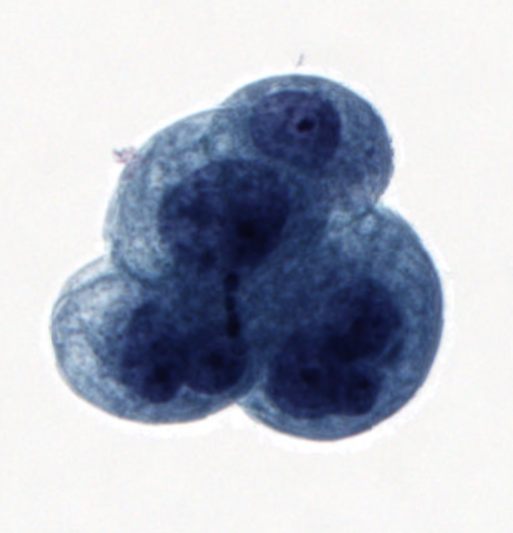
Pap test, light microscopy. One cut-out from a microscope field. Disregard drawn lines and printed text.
{"finding": "atypical glandular cells, favor neoplastic", "category": "epithelial cell abnormality, glandular"}